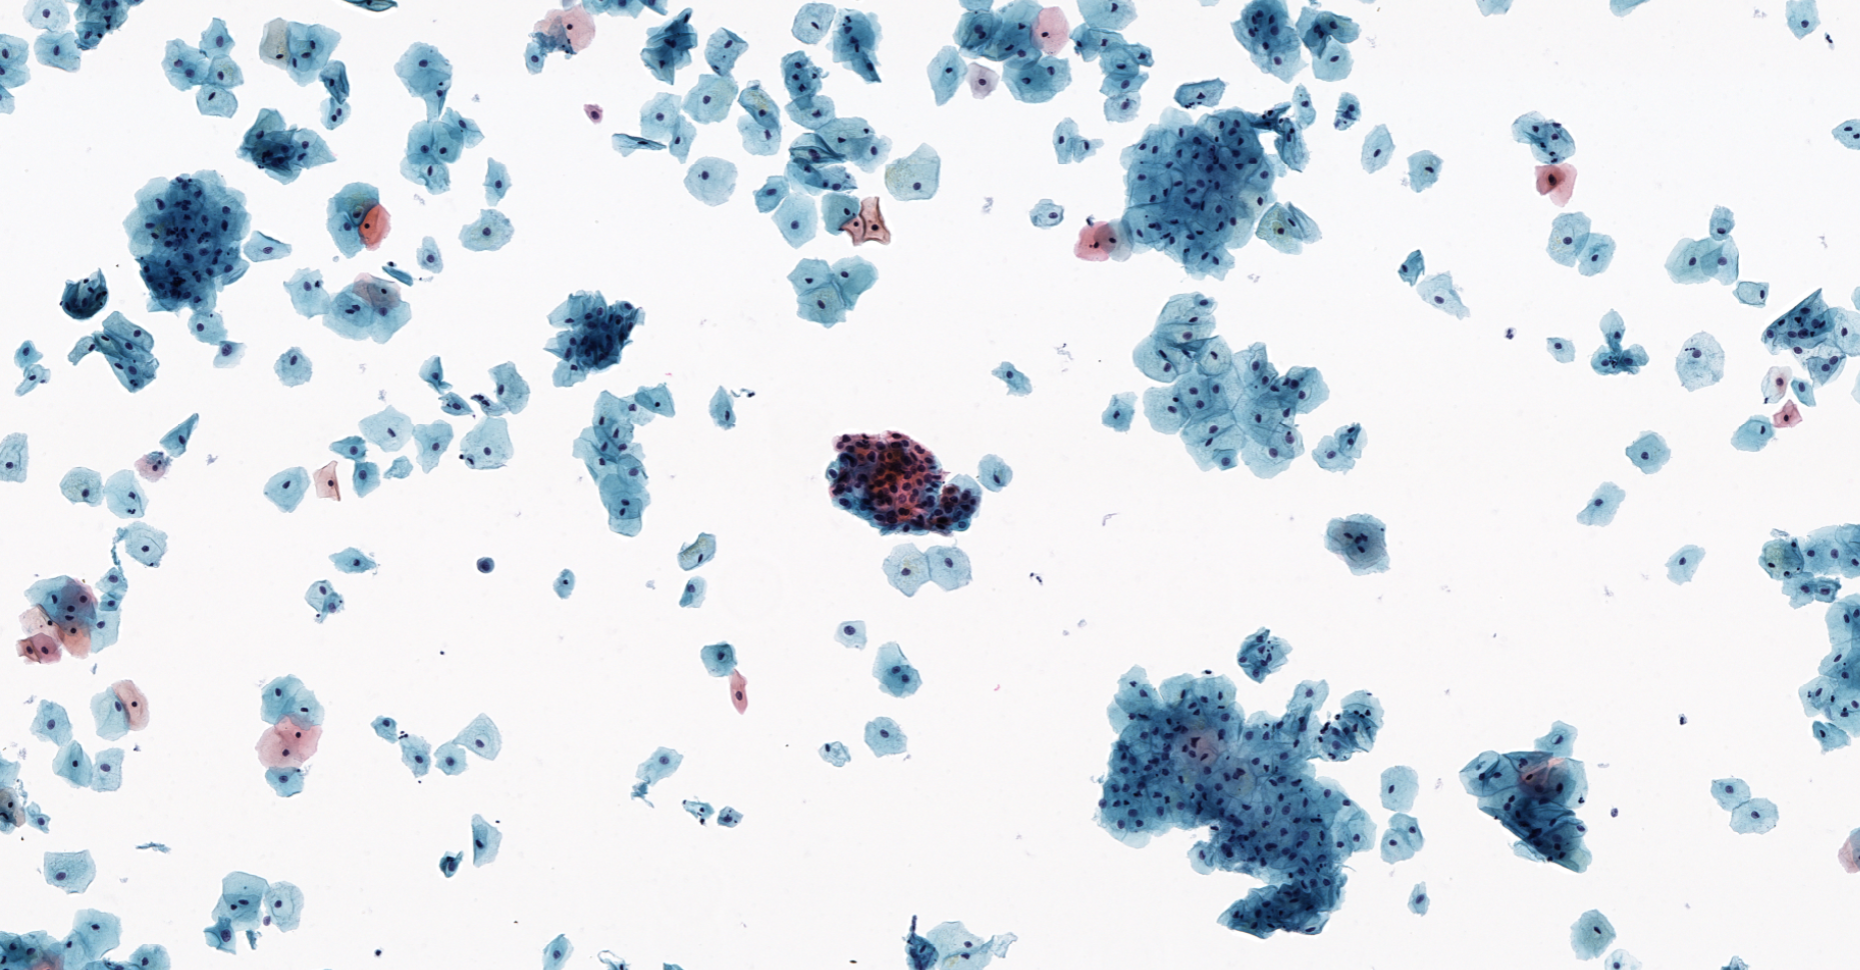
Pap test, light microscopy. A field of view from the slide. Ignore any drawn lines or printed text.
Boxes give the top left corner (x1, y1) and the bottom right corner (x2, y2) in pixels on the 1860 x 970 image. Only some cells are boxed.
HSIL at x1=806, y1=396, x2=1010, y2=543